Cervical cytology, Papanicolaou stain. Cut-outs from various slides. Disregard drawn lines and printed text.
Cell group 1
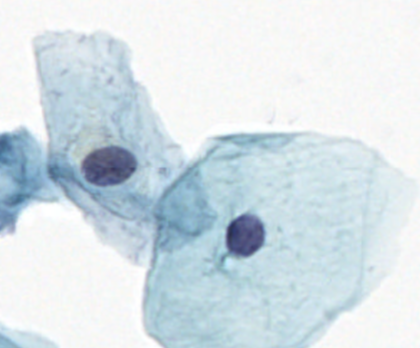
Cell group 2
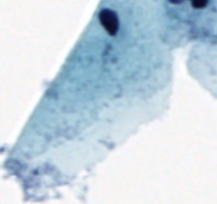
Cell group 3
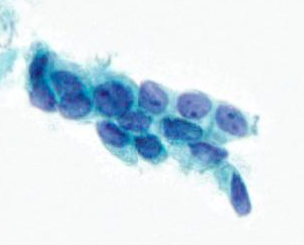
Cell group 1: intermediate squamous cell(s)
Cell group 2: superficial squamous cell(s)
Cell group 3: endocervical glandular cell(s)